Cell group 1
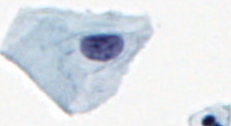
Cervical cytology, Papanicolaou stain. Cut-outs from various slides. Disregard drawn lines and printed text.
This shows intermediate squamous cell(s).
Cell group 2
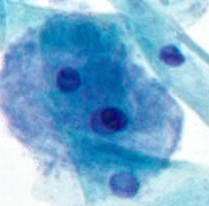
Gardnerella vaginalis (shift in flora suggestive of bacterial vaginosis). Category: organism.
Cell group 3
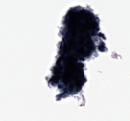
Read as high-grade squamous intraepithelial lesion (HSIL).
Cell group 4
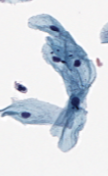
Intermediate squamous cell(s). Category: normal cellular component.
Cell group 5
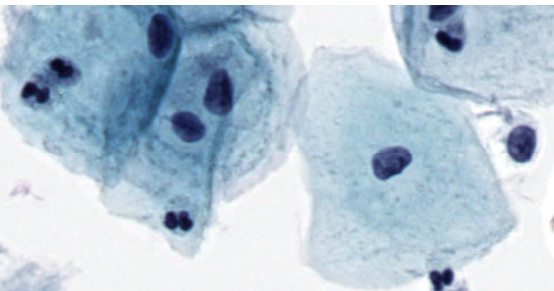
Intermediate squamous cell(s).
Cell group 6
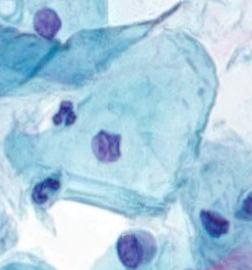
Interpretation: intermediate squamous cell(s).